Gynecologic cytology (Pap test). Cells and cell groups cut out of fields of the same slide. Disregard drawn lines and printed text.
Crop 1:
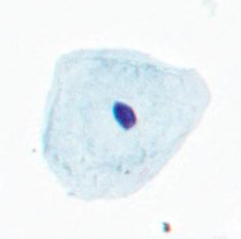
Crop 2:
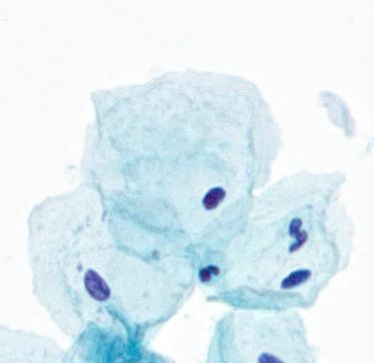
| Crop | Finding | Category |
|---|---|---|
| 1 | superficial squamous cell(s) | normal cellular component |
| 2 | superficial squamous cell(s) | normal cellular component |